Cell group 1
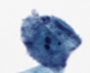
Cervical Pap test under the microscope.
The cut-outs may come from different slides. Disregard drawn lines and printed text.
Shift in flora suggestive of bacterial vaginosis.
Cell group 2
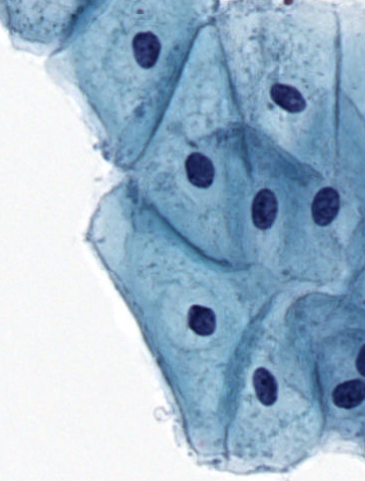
The finding here is intermediate squamous cell(s).
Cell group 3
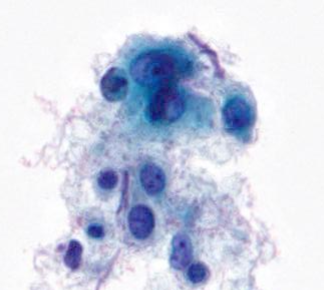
This shows HSIL.
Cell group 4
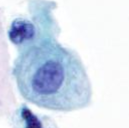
The finding here is parabasal cell(s).
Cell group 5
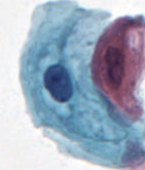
This shows intermediate squamous cell(s).
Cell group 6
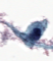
Squamous metaplasia.